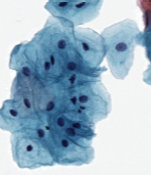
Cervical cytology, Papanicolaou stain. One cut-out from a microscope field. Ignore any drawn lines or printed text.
Intermediate squamous cell(s). Category: normal cellular component.